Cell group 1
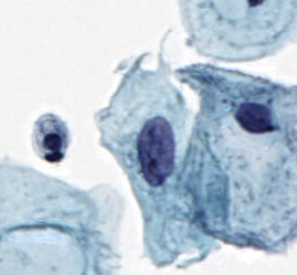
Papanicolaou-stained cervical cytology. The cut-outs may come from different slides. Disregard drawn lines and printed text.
{"finding": "intermediate squamous cell(s)", "category": "normal cellular component"}
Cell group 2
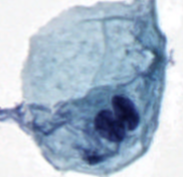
{"finding": "intermediate squamous cell(s)", "category": "normal cellular component"}
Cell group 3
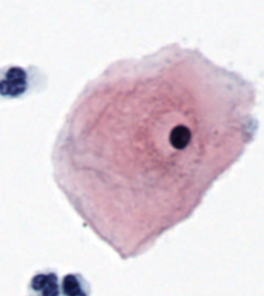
{"finding": "superficial squamous cell(s)", "category": "normal cellular component"}
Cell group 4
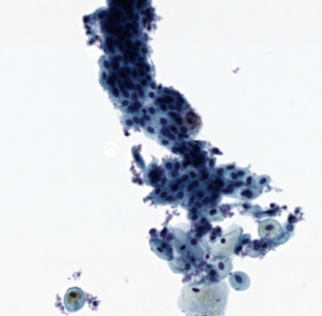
{"finding": "ASC-H", "category": "epithelial cell abnormality, squamous"}
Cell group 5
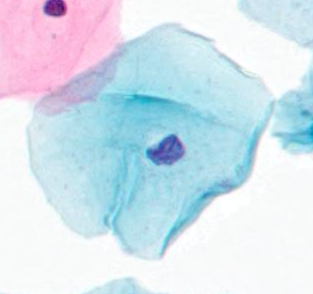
{"finding": "intermediate squamous cell(s)", "category": "normal cellular component"}
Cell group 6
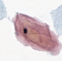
{"finding": "superficial squamous cell(s)", "category": "normal cellular component"}